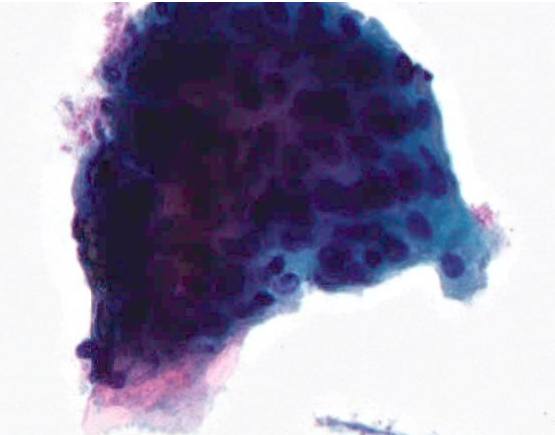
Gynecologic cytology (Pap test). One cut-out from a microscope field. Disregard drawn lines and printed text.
Squamous metaplasia.